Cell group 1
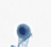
Cervical Pap test under the microscope.
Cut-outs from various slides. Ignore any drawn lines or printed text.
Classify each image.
The finding here is parabasal cell(s).
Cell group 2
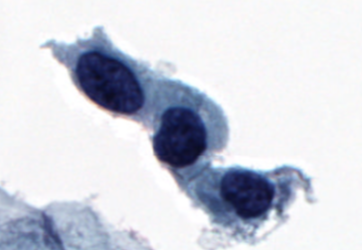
This shows HSIL.
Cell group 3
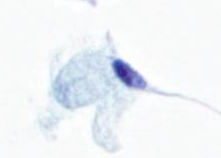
Endocervical glandular cell(s). Category: normal cellular component.
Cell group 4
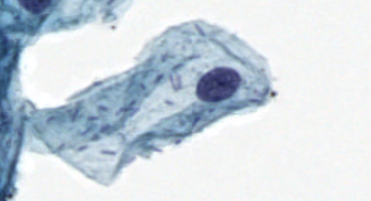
Read as intermediate squamous cell(s).
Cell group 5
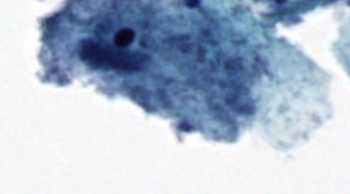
Interpretation: superficial squamous cell(s).